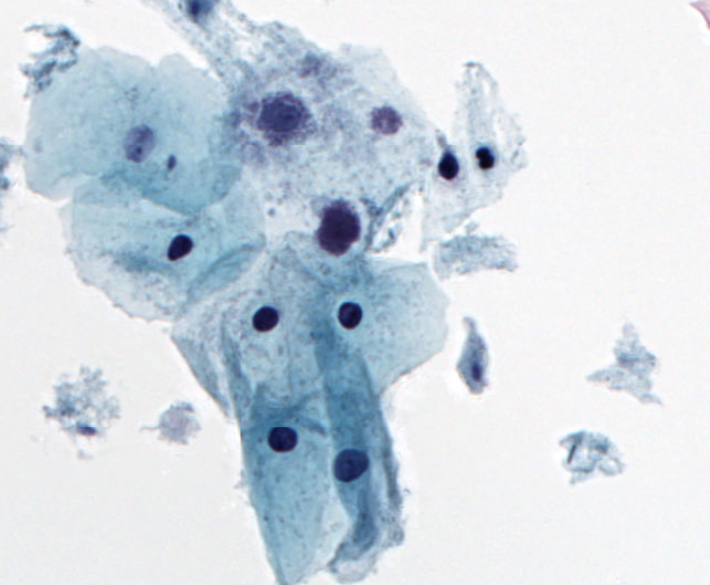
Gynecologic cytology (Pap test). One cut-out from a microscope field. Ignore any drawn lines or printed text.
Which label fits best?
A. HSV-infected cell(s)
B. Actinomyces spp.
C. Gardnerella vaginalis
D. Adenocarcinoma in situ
C. Gardnerella vaginalis